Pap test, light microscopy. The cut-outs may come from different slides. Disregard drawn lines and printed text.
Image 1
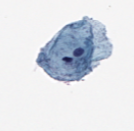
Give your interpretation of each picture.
Seen here: intermediate squamous cell(s) (category: normal cellular component).
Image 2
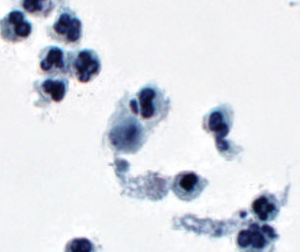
The finding here is Trichomonas vaginalis.
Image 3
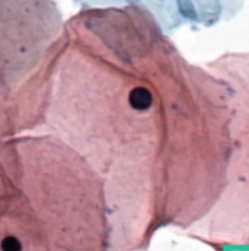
The finding here is superficial squamous cell(s).
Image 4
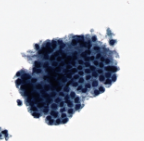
Seen here: endocervical glandular cell(s) (category: normal cellular component).